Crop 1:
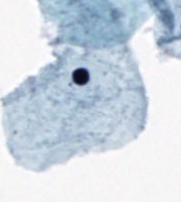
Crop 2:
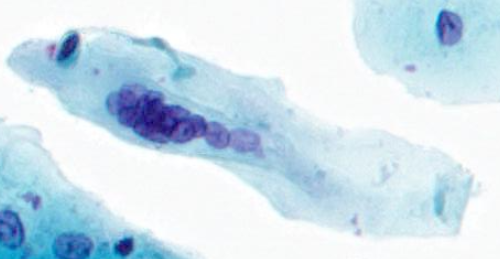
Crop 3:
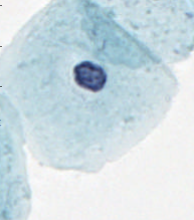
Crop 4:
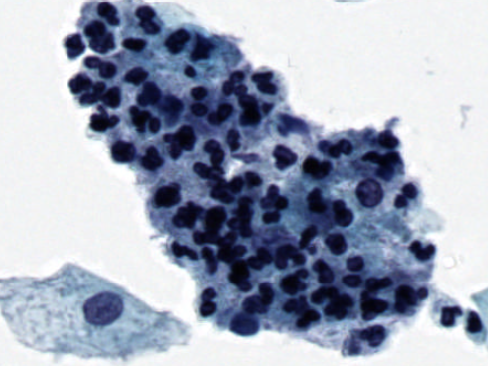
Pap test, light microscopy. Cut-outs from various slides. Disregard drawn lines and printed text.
Crop 1: intermediate squamous cell(s)
Crop 2: low-grade squamous intraepithelial lesion (LSIL)
Crop 3: intermediate squamous cell(s)
Crop 4: polymorphonuclear neutrophil(s)